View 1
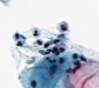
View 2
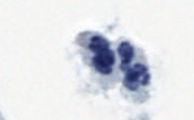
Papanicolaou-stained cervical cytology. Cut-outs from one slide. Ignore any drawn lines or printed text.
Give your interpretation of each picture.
View 1: polymorphonuclear neutrophil(s)
View 2: polymorphonuclear neutrophil(s)